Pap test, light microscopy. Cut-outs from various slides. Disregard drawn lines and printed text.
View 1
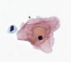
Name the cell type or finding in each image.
Superficial squamous cell(s). Category: normal cellular component.
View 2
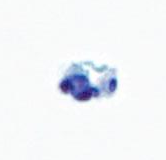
Interpretation: neutrophil(s).